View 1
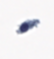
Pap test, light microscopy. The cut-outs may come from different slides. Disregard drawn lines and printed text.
Finding: endocervical glandular cell(s)
Category: normal cellular component
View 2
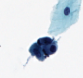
Finding: parabasal cell(s)
Category: normal cellular component
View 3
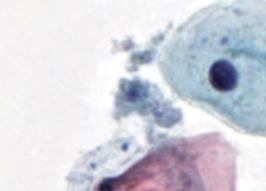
Finding: Trichomonas vaginalis
Category: organism
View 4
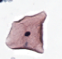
Finding: superficial squamous cell(s)
Category: normal cellular component